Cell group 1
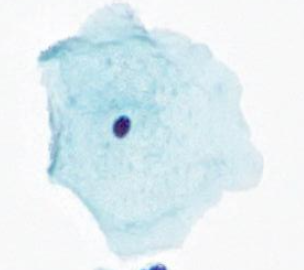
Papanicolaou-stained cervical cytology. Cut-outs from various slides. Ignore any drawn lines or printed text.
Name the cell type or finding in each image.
Interpretation: superficial squamous cell(s).
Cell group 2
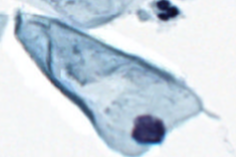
The finding here is intermediate squamous cell(s).
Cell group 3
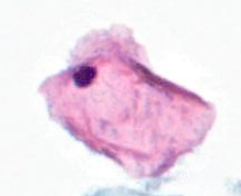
Superficial squamous cell(s). Category: normal cellular component.
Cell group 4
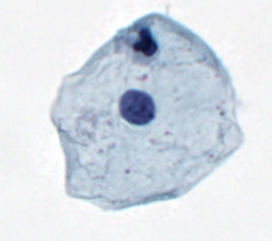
Seen here: intermediate squamous cell(s) (category: normal cellular component).